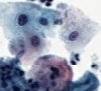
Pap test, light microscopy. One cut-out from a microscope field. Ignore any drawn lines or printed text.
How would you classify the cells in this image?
This shows squamous cell(s) with repair.